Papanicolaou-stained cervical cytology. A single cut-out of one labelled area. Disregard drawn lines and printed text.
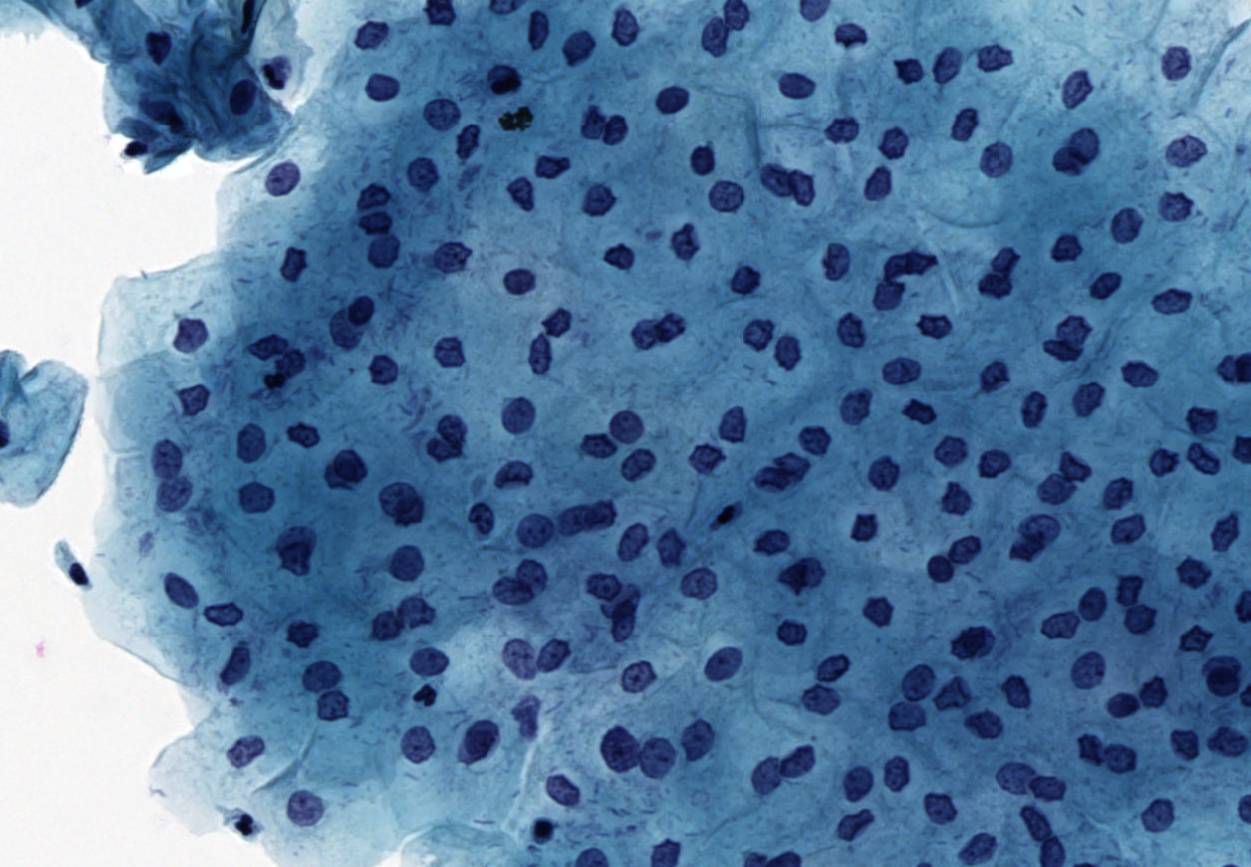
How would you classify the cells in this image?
Seen here: intermediate squamous cell(s) (category: normal cellular component).